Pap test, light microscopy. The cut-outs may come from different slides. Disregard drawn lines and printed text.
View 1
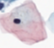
{"finding": "superficial squamous cell(s)", "category": "normal cellular component"}
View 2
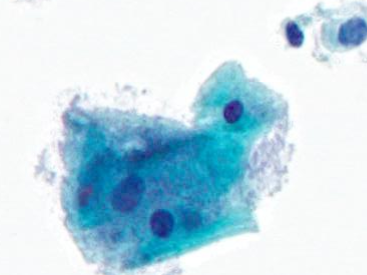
{"finding": "Gardnerella vaginalis", "category": "organism"}
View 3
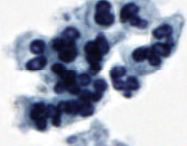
{"finding": "neutrophil(s)"}
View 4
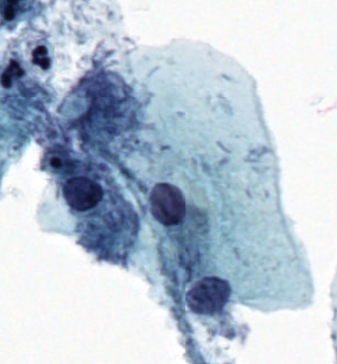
{"finding": "intermediate squamous cell(s)", "category": "normal cellular component"}